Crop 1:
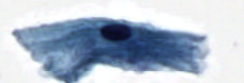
Cervical cytology, Papanicolaou stain.
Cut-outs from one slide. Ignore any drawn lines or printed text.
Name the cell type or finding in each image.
Superficial squamous cell(s).
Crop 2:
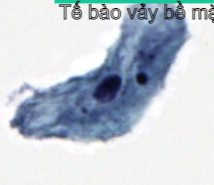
Seen here: Gardnerella vaginalis (category: organism).
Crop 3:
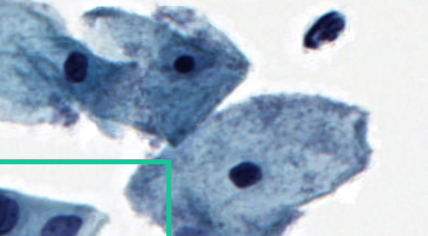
This shows superficial squamous cell(s).
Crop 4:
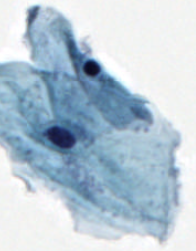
Superficial squamous cell(s).
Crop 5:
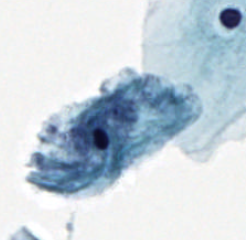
The finding here is superficial squamous cell(s).
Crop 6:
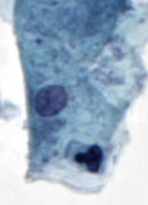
Seen here: intermediate squamous cell(s) (category: normal cellular component).